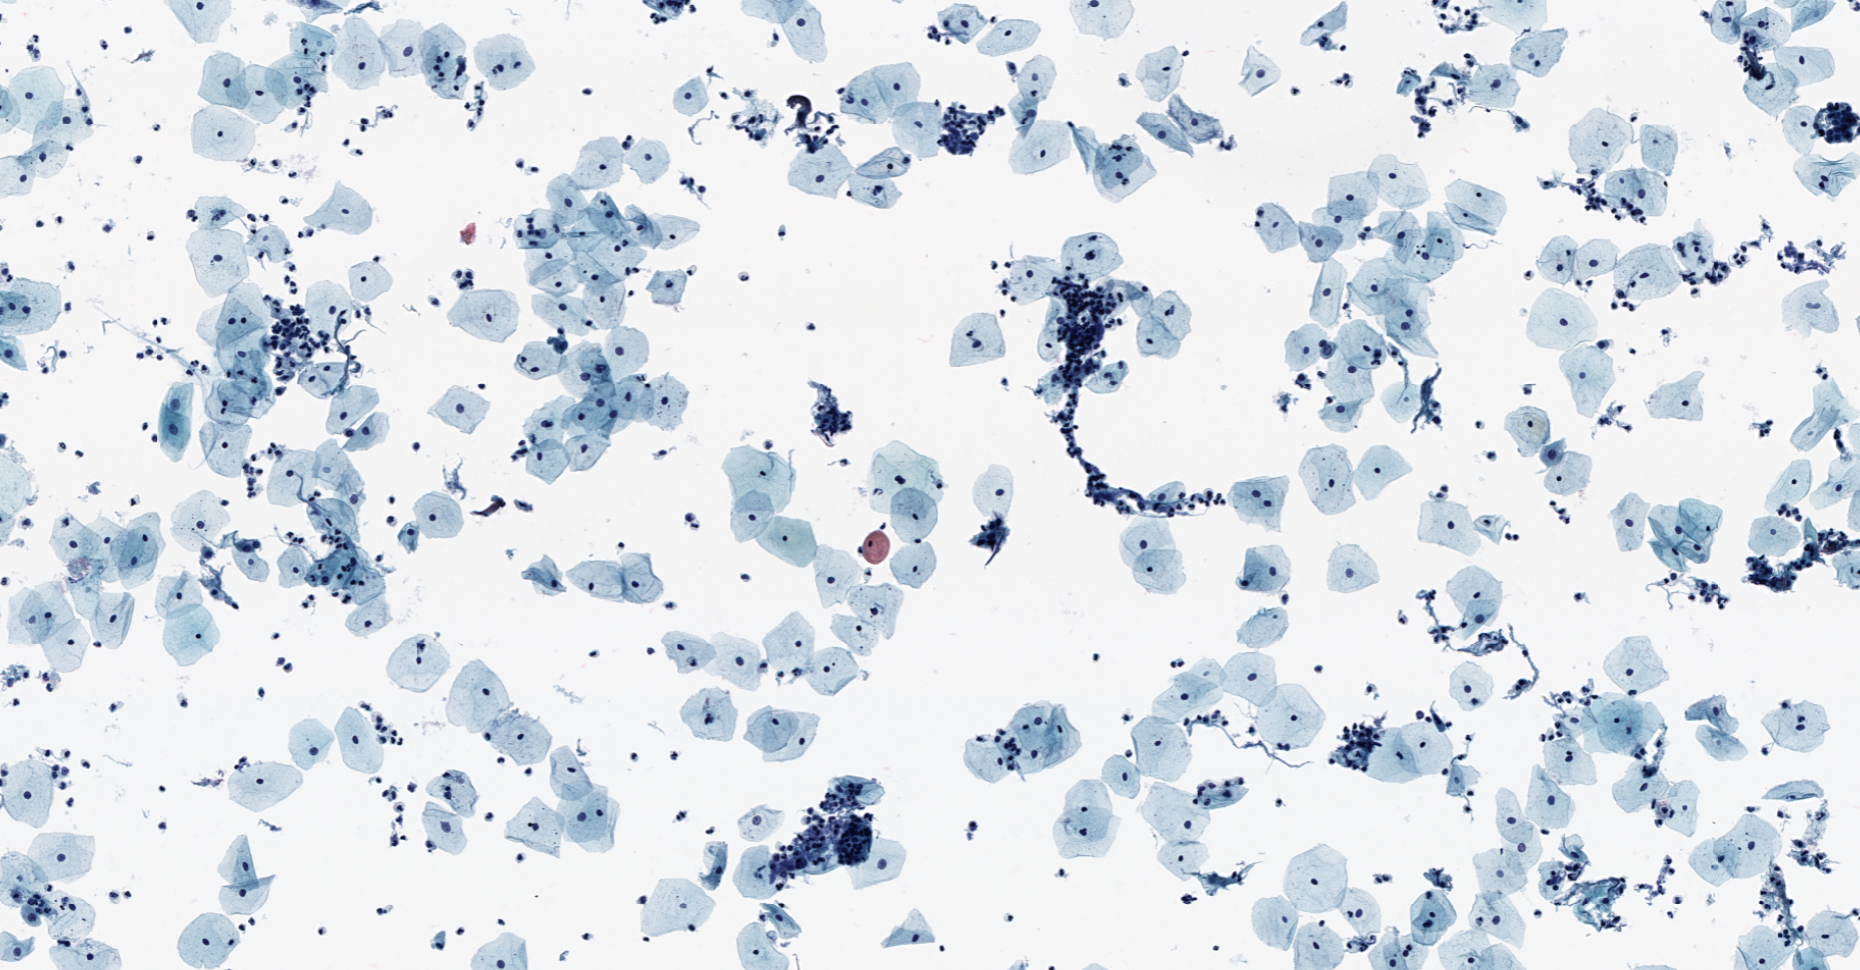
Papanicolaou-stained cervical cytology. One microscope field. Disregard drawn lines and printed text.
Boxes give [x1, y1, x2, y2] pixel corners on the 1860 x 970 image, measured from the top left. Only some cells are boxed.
Polymorphonuclear neutrophil(s) at [354, 693, 430, 758]
Polymorphonuclear neutrophil(s) at [371, 784, 429, 864]
Polymorphonuclear neutrophil(s) at [412, 245, 486, 316]
Polymorphonuclear neutrophil(s) at [769, 772, 879, 881]
Polymorphonuclear neutrophil(s) at [936, 97, 1016, 193]
Polymorphonuclear neutrophil(s) at [1321, 59, 1362, 102]
Polymorphonuclear neutrophil(s) at [1324, 714, 1381, 776]
Polymorphonuclear neutrophil(s) at [1403, 77, 1476, 148]
Polymorphonuclear neutrophil(s) at [1746, 407, 1785, 452]